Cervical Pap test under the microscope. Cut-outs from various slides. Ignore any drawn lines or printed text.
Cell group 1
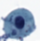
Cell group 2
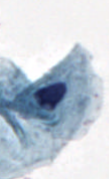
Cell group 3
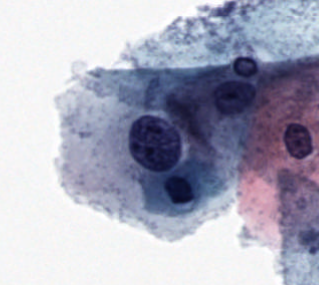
Cell group 1: parabasal cell(s)
Cell group 2: intermediate squamous cell(s)
Cell group 3: atypical squamous cells of undetermined significance (ASC-US)